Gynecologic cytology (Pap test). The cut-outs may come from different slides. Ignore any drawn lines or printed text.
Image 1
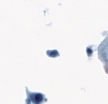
Finding: Trichomonas vaginalis
Category: organism
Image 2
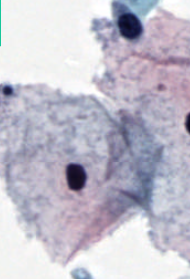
Finding: superficial squamous cell(s)
Category: normal cellular component
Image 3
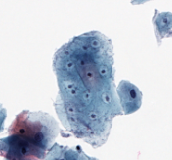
Finding: squamous cell(s) with a perinuclear halo